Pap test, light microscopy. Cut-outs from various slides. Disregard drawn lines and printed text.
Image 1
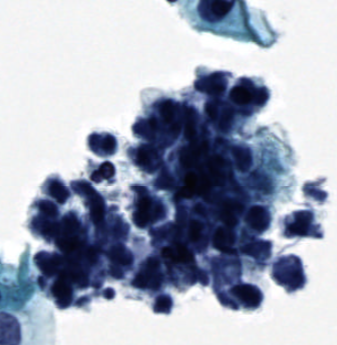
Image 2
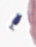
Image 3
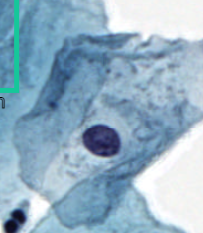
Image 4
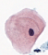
{"image_1": "neutrophil(s)", "image_2": "endocervical cell(s)", "image_3": "intermediate squamous cell(s)", "image_4": "superficial squamous cell(s)"}